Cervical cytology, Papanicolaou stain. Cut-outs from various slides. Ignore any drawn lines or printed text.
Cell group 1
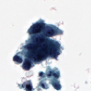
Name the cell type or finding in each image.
This shows ASC-H.
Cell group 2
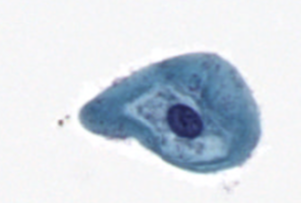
Interpretation: atypical squamous cells of undetermined significance (ASC-US).
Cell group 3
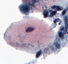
Superficial squamous cell(s).
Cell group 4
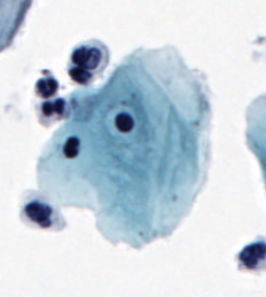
The finding here is superficial squamous cell(s).
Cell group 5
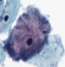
This shows shift in flora suggestive of bacterial vaginosis.
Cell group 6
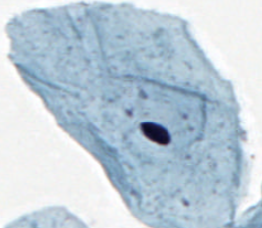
Superficial squamous cell(s).